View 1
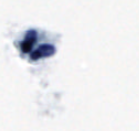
Papanicolaou-stained cervical cytology.
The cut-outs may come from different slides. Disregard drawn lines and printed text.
Read as polymorphonuclear neutrophil(s).
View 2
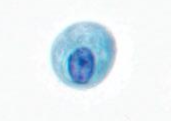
Parabasal cell(s). Category: normal cellular component.
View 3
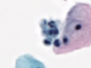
The finding here is Trichomonas vaginalis.
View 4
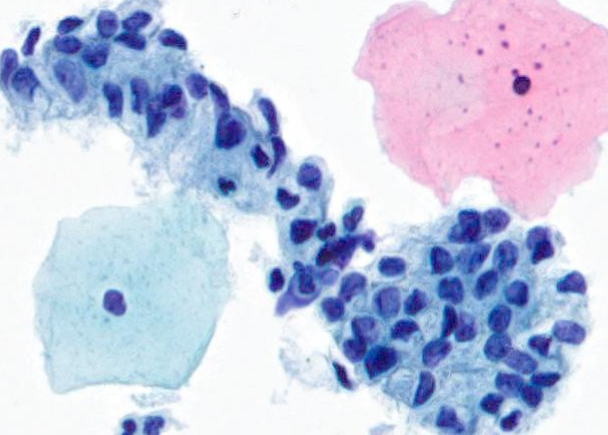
Read as endocervical cell(s).
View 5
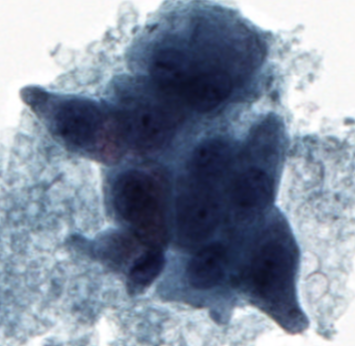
This shows parabasal cell(s).
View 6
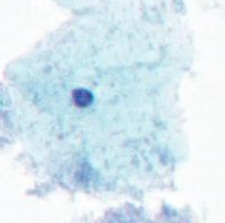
Gardnerella vaginalis.
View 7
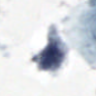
Interpretation: Trichomonas vaginalis.
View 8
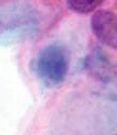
This shows Trichomonas vaginalis.